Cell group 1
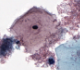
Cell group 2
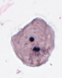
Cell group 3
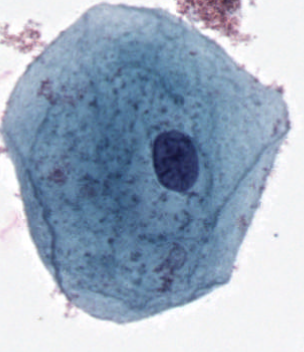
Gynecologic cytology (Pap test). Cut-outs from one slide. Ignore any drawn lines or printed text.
Cell group 1: superficial squamous cell(s)
Cell group 2: superficial squamous cell(s)
Cell group 3: intermediate squamous cell(s)